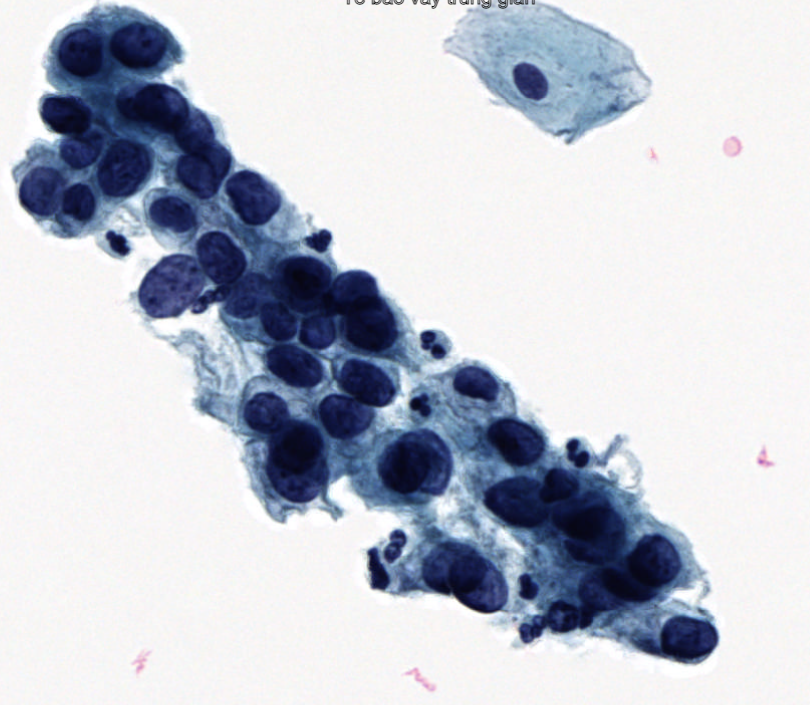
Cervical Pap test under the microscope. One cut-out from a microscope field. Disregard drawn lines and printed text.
This shows high-grade squamous intraepithelial lesion (HSIL).